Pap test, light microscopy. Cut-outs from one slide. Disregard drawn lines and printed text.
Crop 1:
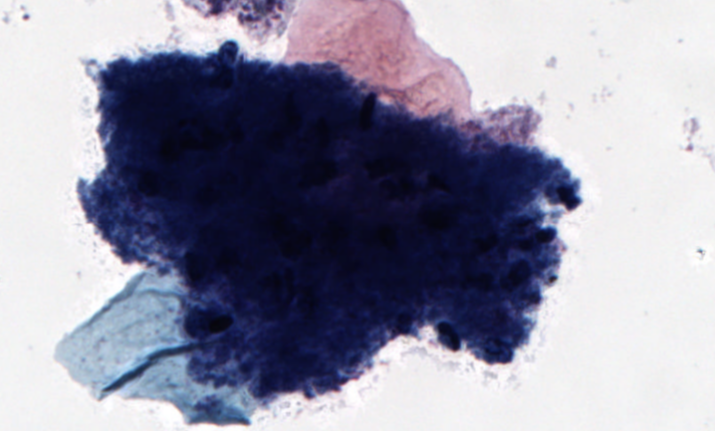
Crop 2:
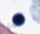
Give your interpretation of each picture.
Crop 1: Actinomyces spp.
Crop 2: ASC-H